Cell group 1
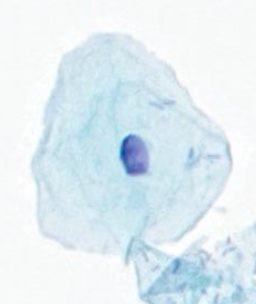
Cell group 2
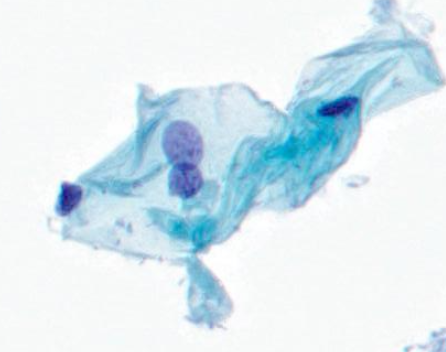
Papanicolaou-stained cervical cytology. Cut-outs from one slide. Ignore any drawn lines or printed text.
{"cell_group_1": "intermediate squamous cell(s)", "cell_group_2": "intermediate squamous cell(s)"}